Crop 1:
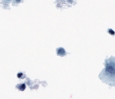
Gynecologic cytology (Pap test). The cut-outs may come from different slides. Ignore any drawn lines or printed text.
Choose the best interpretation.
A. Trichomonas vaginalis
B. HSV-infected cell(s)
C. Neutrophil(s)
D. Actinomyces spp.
A. Trichomonas vaginalis
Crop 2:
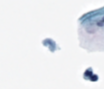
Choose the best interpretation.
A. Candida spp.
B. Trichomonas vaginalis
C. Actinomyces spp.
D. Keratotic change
B. Trichomonas vaginalis
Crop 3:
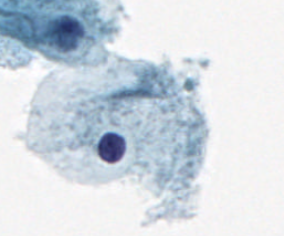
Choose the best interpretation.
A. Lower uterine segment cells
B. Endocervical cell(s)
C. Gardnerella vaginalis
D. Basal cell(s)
C. Gardnerella vaginalis